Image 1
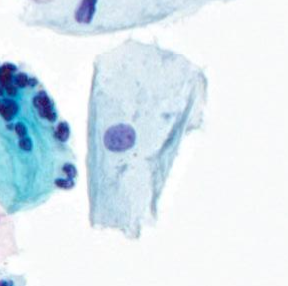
Gynecologic cytology (Pap test).
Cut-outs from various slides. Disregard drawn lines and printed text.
{"finding": "intermediate squamous cell(s)", "category": "normal cellular component"}
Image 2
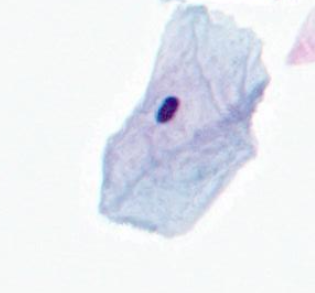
{"finding": "superficial squamous cell(s)", "category": "normal cellular component"}
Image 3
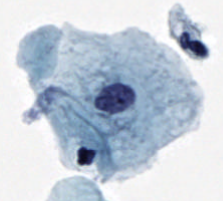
{"finding": "intermediate squamous cell(s)", "category": "normal cellular component"}